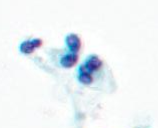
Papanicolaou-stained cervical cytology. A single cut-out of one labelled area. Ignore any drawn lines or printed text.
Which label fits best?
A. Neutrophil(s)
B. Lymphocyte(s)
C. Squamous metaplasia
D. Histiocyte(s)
A. Neutrophil(s)